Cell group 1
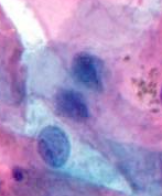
Cervical cytology, Papanicolaou stain.
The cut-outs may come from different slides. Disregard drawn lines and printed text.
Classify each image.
Trichomonas vaginalis.
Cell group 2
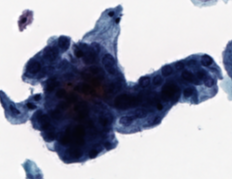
Seen here: HSIL (category: epithelial cell abnormality, squamous).
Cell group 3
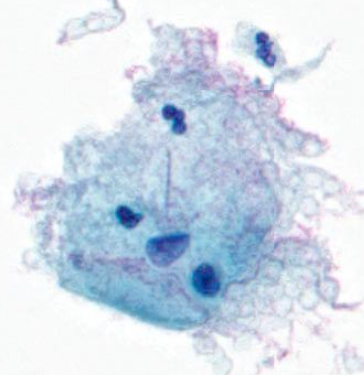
Seen here: intermediate squamous cell(s) (category: normal cellular component).
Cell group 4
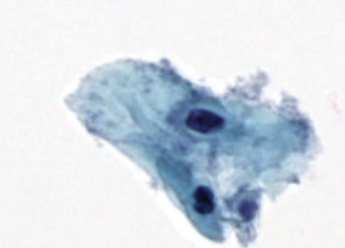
Gardnerella vaginalis. Category: organism.
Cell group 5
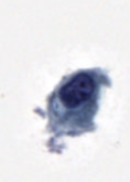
This shows ASC-H.
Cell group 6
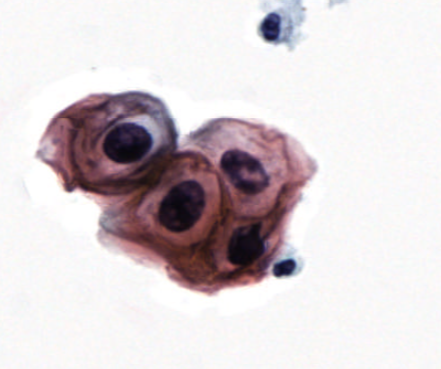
Low-grade squamous intraepithelial lesion (LSIL).